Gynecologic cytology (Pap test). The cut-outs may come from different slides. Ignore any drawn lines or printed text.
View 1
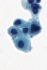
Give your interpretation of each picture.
Parabasal cell(s).
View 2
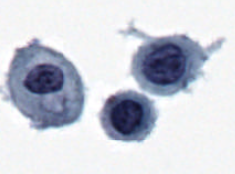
HSIL. Category: epithelial cell abnormality, squamous.
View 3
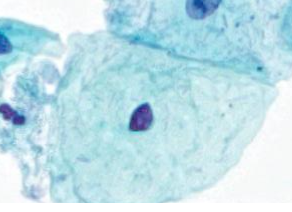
Interpretation: superficial squamous cell(s).